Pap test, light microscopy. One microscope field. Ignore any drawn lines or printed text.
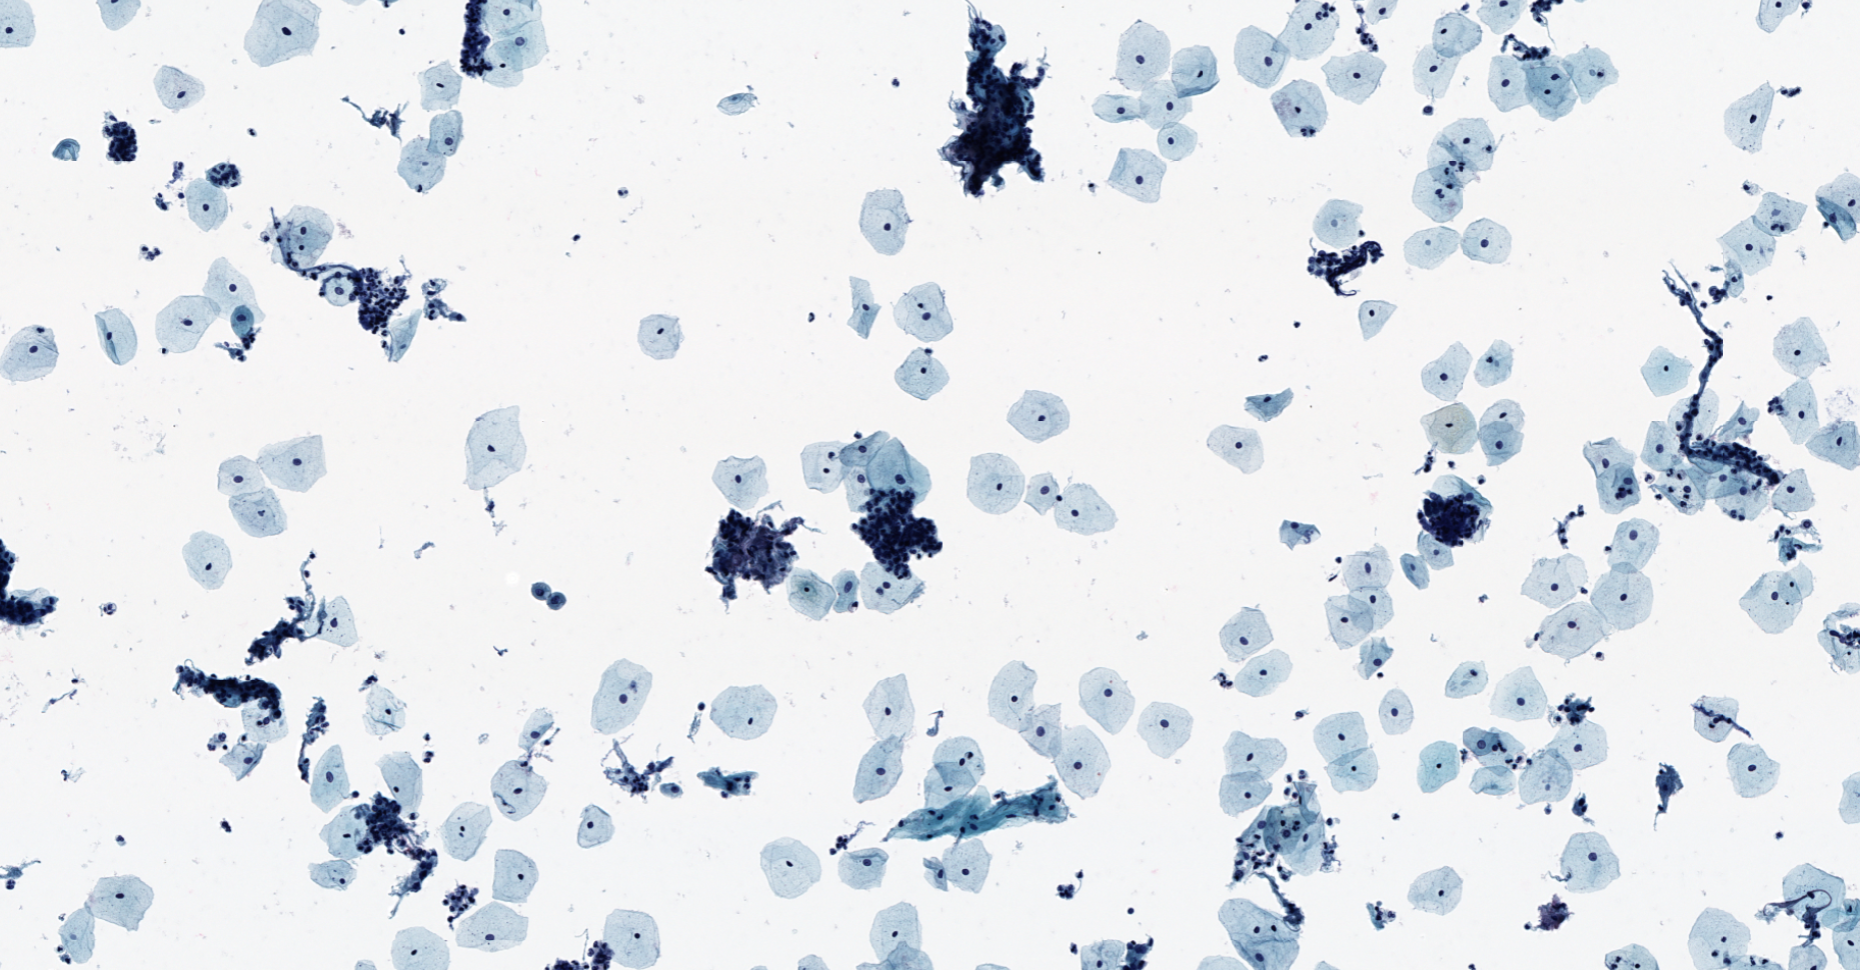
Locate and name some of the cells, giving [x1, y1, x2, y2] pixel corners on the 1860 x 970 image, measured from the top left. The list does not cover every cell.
Neutrophil(s) at [349, 263, 484, 355]
Basal cell(s) at [514, 549, 637, 665]
Neutrophil(s) at [655, 754, 772, 827]
Squamous metaplasia at [1548, 689, 1605, 731]